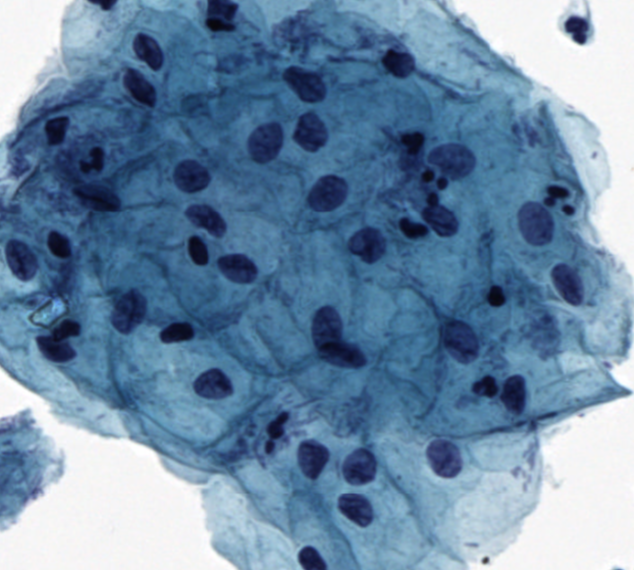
Cervical Pap test under the microscope.
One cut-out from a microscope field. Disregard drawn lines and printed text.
Intermediate squamous cell(s).